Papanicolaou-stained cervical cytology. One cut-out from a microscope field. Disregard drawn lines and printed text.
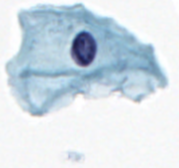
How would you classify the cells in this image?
The finding here is intermediate squamous cell(s).